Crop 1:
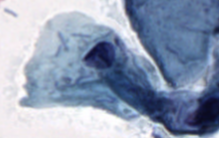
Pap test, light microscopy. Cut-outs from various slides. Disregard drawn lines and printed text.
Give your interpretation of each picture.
Seen here: intermediate squamous cell(s) (category: normal cellular component).
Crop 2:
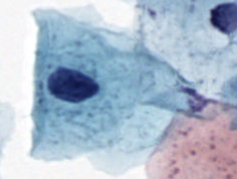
Seen here: intermediate squamous cell(s) (category: normal cellular component).
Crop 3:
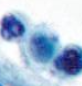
Trichomonas vaginalis. Category: organism.
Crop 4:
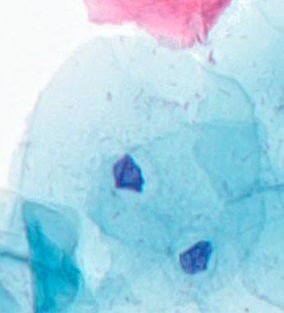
Seen here: intermediate squamous cell(s) (category: normal cellular component).
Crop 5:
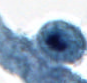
The finding here is parabasal cell(s).